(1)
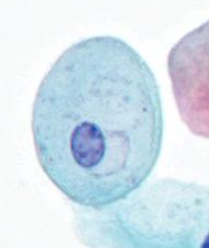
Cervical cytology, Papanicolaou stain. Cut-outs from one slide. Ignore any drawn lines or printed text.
Read as intermediate squamous cell(s).
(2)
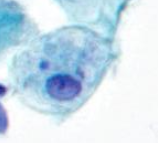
The finding here is intermediate squamous cell(s).
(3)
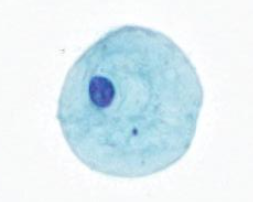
Seen here: intermediate squamous cell(s) (category: normal cellular component).
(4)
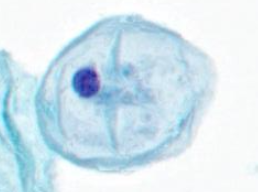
Seen here: intermediate squamous cell(s) (category: normal cellular component).
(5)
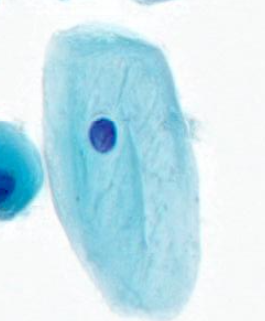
Intermediate squamous cell(s).